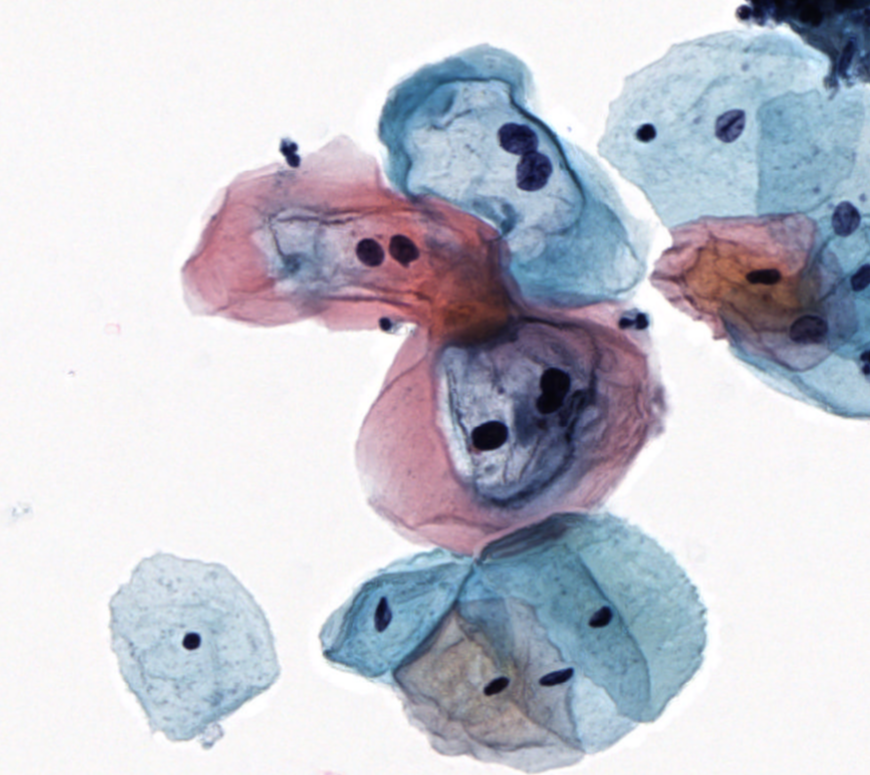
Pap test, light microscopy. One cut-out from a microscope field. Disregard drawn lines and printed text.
Read as LSIL.